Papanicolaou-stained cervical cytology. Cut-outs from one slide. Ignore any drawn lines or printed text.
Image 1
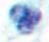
{"finding": "neutrophil(s)"}
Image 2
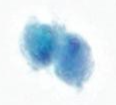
{"finding": "Trichomonas vaginalis", "category": "organism"}
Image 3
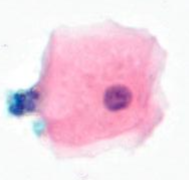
{"finding": "superficial squamous cell(s)", "category": "normal cellular component"}
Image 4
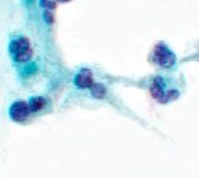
{"finding": "neutrophil(s)"}
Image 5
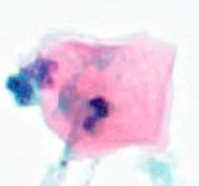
{"finding": "superficial squamous cell(s)", "category": "normal cellular component"}
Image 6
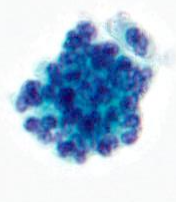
{"finding": "neutrophil(s)"}